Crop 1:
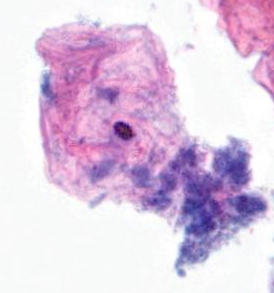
Cervical cytology, Papanicolaou stain.
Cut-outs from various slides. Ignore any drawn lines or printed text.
Shift in flora suggestive of bacterial vaginosis. Category: organism.
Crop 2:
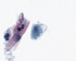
Seen here: Trichomonas vaginalis (category: organism).
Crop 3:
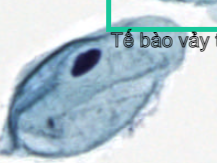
Read as intermediate squamous cell(s).
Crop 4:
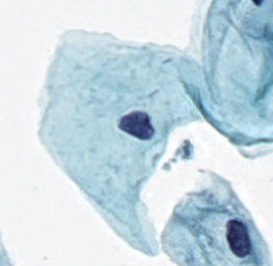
Interpretation: intermediate squamous cell(s).
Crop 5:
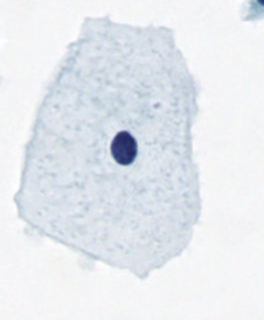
Intermediate squamous cell(s).
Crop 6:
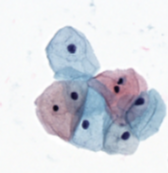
Seen here: superficial squamous cell(s) (category: normal cellular component).
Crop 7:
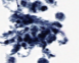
Neutrophil(s).
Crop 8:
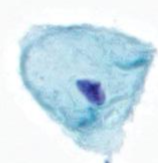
This shows intermediate squamous cell(s).